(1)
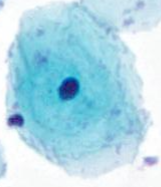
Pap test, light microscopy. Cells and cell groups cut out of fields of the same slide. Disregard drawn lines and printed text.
Read as superficial squamous cell(s).
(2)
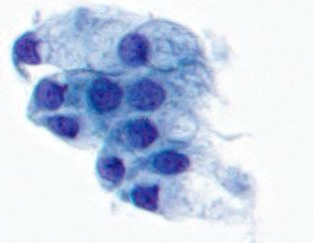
Seen here: endocervical cell(s) (category: normal cellular component).
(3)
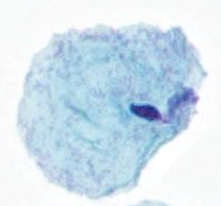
The finding here is superficial squamous cell(s).
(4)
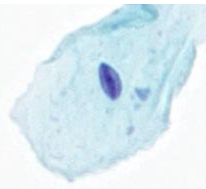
The finding here is intermediate squamous cell(s).
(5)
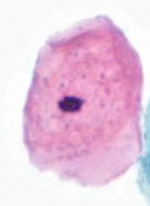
Superficial squamous cell(s).